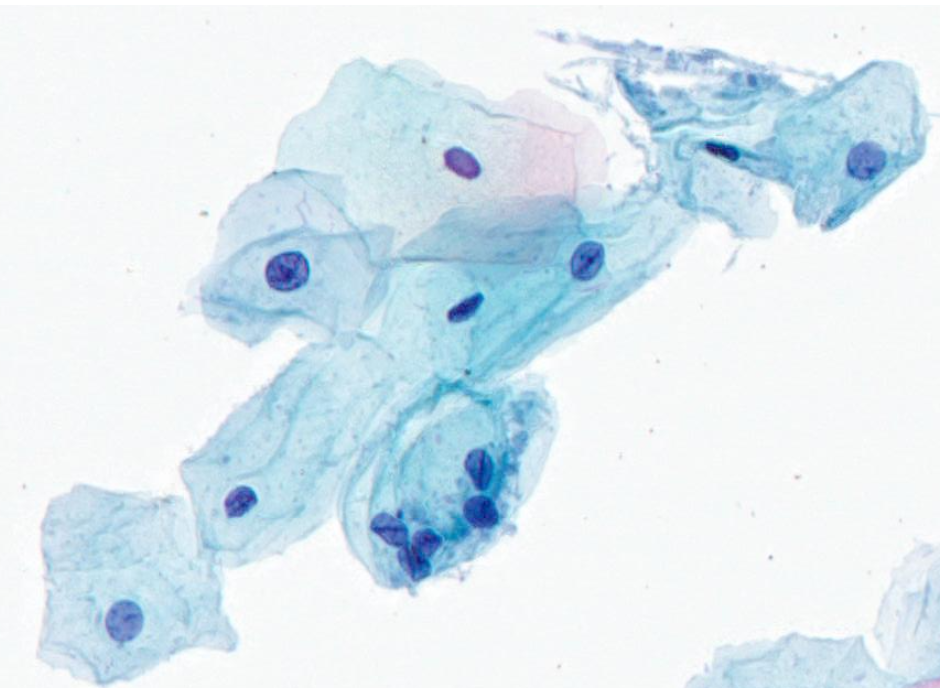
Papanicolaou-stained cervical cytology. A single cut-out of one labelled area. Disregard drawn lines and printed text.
{"finding": "intermediate squamous cell(s)", "category": "normal cellular component"}